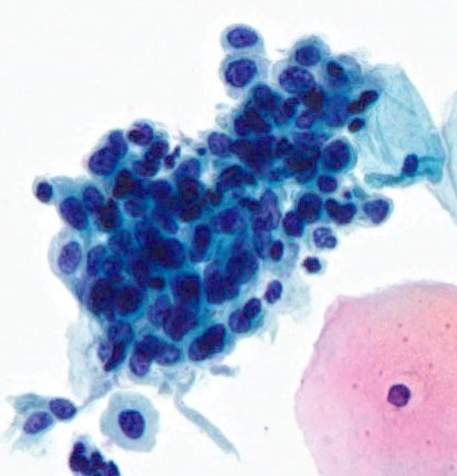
Papanicolaou-stained cervical cytology.
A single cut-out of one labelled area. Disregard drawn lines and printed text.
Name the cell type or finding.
Read as high-grade squamous intraepithelial lesion (HSIL).